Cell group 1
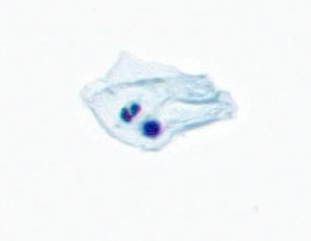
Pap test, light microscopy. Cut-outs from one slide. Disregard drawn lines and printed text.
Interpretation: superficial squamous cell(s).
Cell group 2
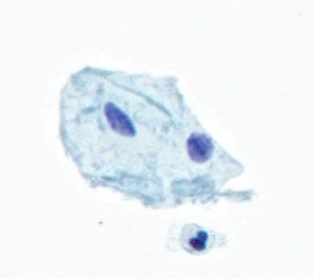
Interpretation: intermediate squamous cell(s).
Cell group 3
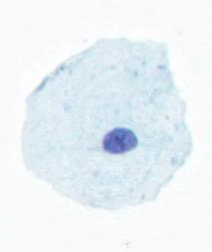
Intermediate squamous cell(s). Category: normal cellular component.
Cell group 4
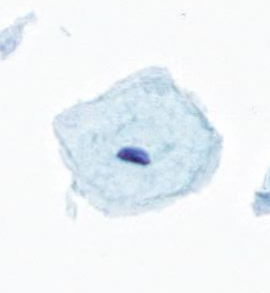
This shows superficial squamous cell(s).
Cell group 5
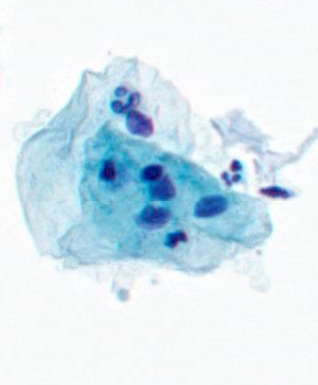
This shows intermediate squamous cell(s).
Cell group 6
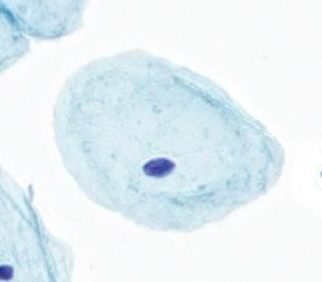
Interpretation: superficial squamous cell(s).
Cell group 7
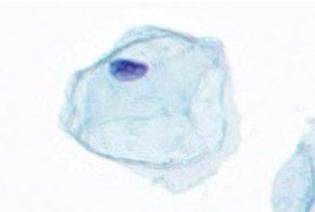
Intermediate squamous cell(s). Category: normal cellular component.
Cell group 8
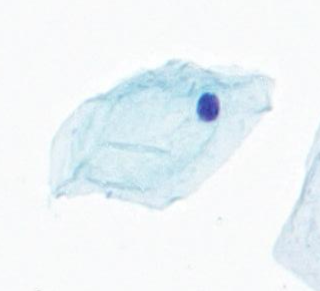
Superficial squamous cell(s). Category: normal cellular component.